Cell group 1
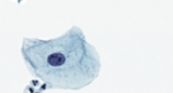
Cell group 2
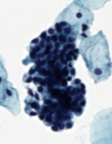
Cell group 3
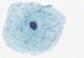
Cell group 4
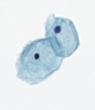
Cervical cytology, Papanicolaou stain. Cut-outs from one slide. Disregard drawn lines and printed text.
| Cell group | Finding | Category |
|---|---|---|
| 1 | intermediate squamous cell(s) | normal cellular component |
| 2 | endocervical cell(s) | normal cellular component |
| 3 | intermediate squamous cell(s) | normal cellular component |
| 4 | superficial squamous cell(s) | normal cellular component |